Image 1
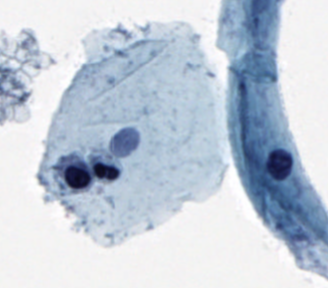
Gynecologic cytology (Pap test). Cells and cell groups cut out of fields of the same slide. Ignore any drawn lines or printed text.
Seen here: intermediate squamous cell(s) (category: normal cellular component).
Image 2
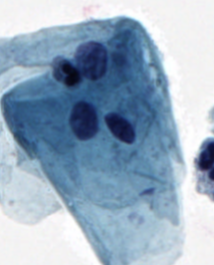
Intermediate squamous cell(s). Category: normal cellular component.
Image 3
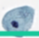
This shows squamous metaplasia.
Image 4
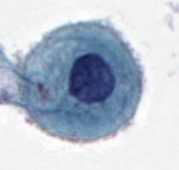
Read as squamous metaplasia.